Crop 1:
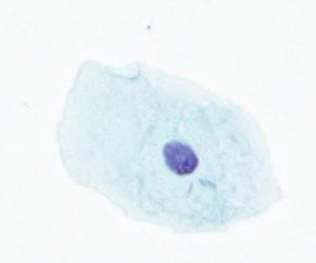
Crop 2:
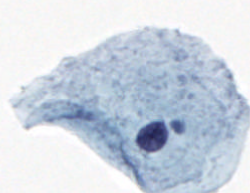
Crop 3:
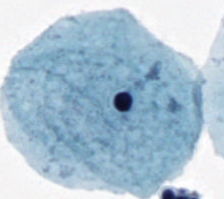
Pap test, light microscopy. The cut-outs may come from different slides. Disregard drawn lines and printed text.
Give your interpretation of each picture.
Crop 1: superficial squamous cell(s)
Crop 2: intermediate squamous cell(s)
Crop 3: superficial squamous cell(s)